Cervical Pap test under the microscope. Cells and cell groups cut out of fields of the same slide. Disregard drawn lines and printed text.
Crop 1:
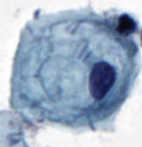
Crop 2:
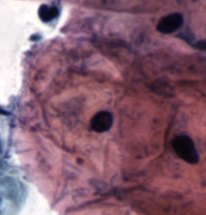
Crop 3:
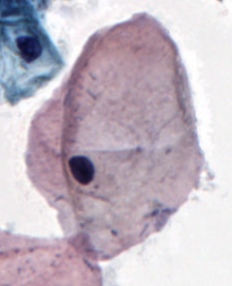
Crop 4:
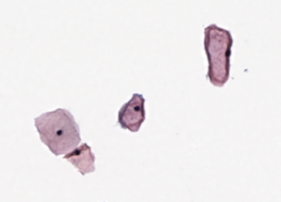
Crop 1: intermediate squamous cell(s)
Crop 2: superficial squamous cell(s)
Crop 3: superficial squamous cell(s)
Crop 4: superficial squamous cell(s)